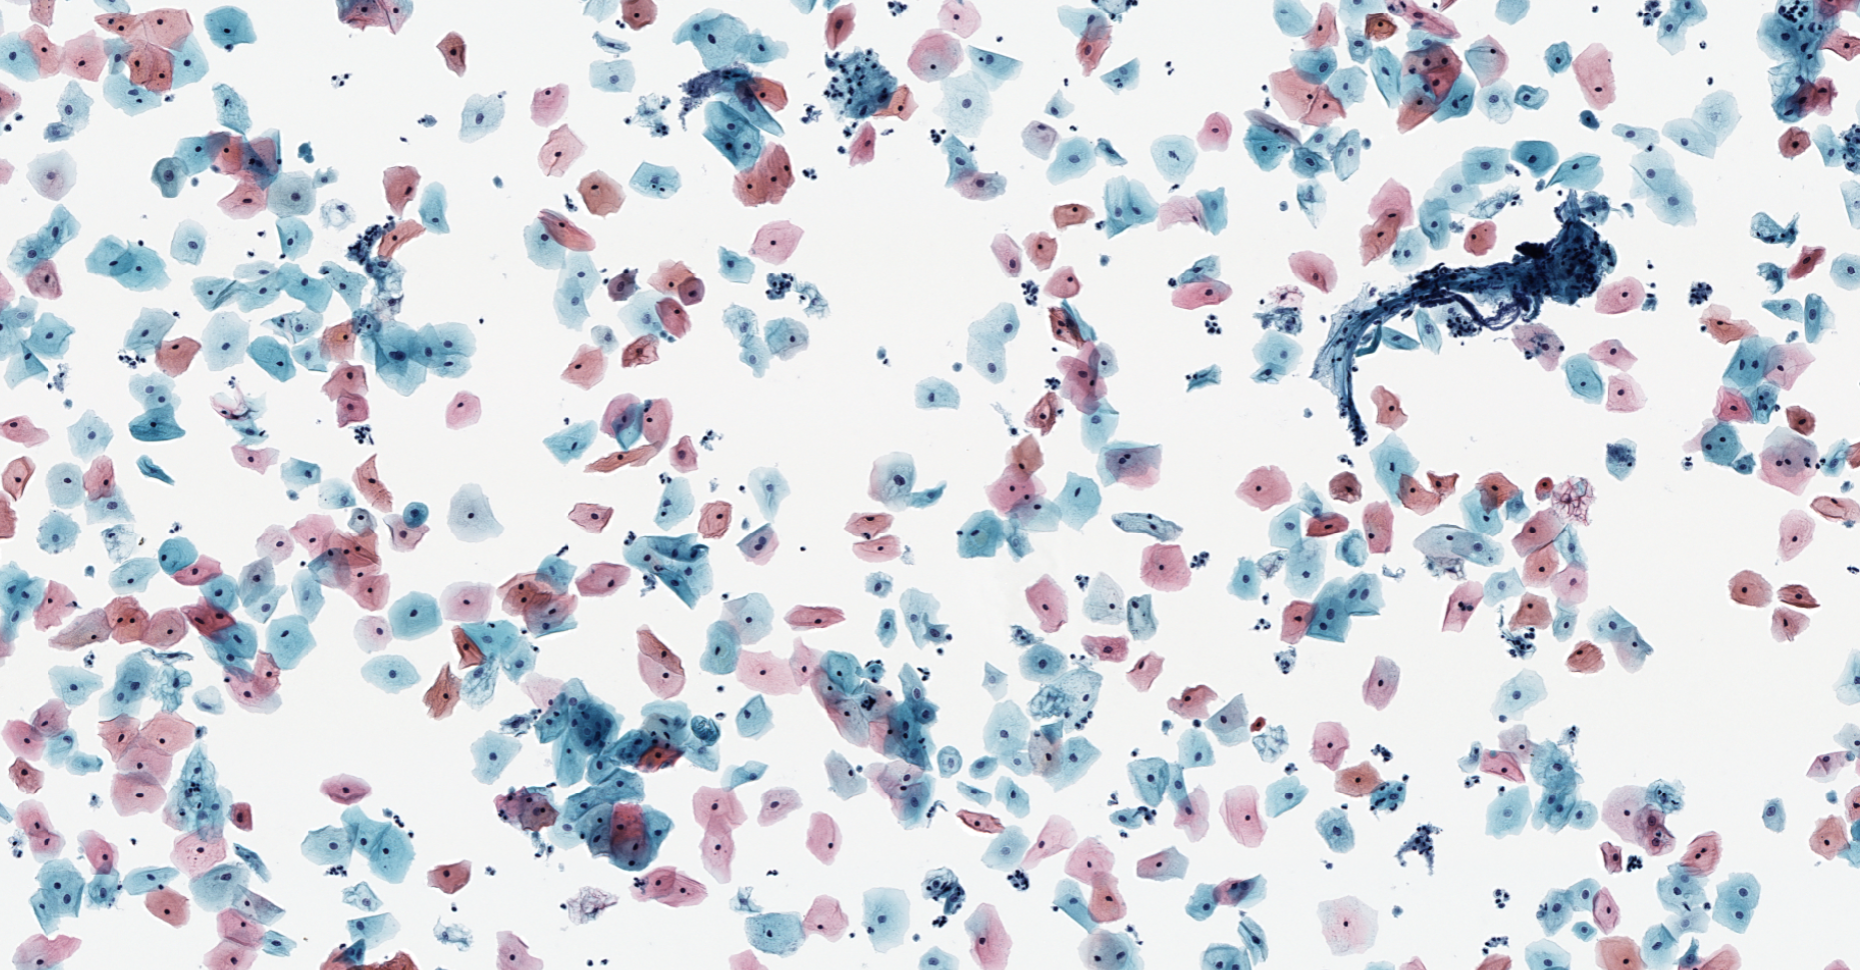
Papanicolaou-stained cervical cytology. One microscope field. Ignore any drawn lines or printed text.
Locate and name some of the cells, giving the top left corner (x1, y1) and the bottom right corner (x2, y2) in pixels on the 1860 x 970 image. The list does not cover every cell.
- x1=851, y1=430, x2=959, y2=540: intermediate squamous cell(s)